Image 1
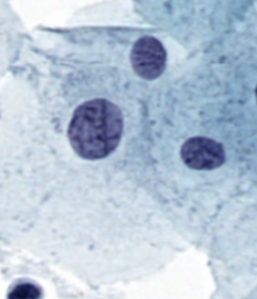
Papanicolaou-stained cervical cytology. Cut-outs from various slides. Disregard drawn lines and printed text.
Read as atypical squamous cells of undetermined significance (ASC-US).
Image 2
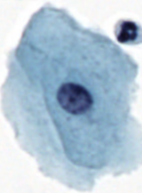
The finding here is intermediate squamous cell(s).
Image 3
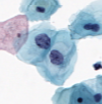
The finding here is LSIL.